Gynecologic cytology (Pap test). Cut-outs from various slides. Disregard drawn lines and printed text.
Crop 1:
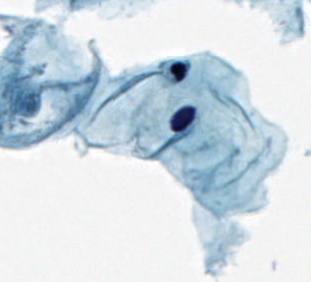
Read as superficial squamous cell(s).
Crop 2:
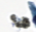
Polymorphonuclear neutrophil(s).
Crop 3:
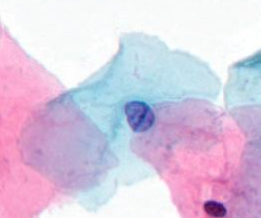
The finding here is intermediate squamous cell(s).
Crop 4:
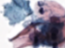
Keratotic change.
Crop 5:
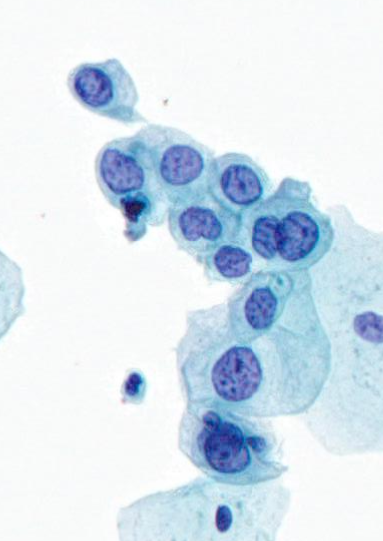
The finding here is low-grade squamous intraepithelial lesion (LSIL).